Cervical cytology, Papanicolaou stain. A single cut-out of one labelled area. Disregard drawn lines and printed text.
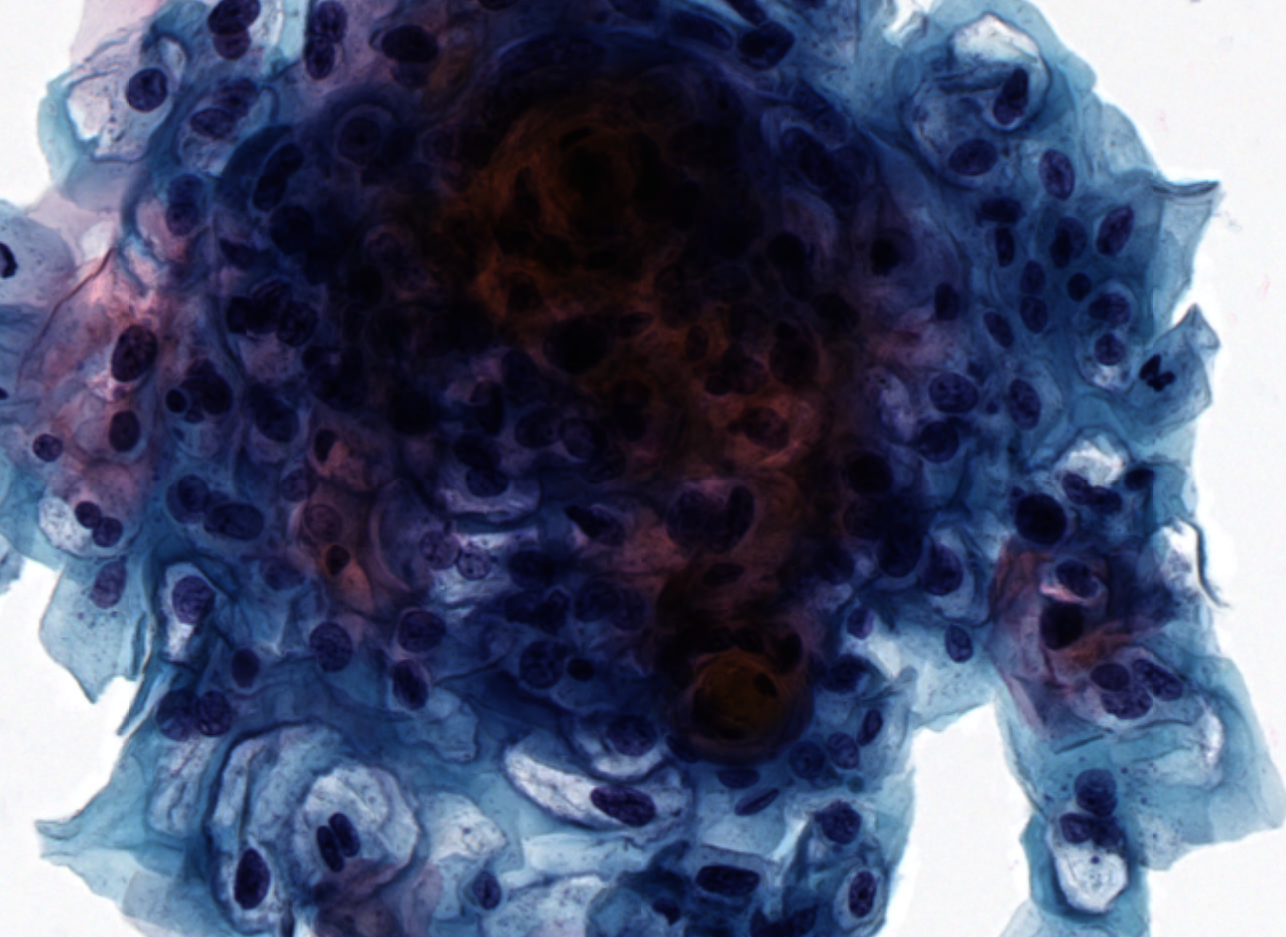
This shows LSIL.